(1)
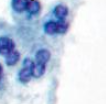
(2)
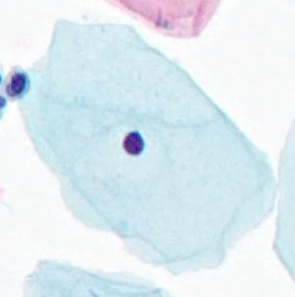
Gynecologic cytology (Pap test).
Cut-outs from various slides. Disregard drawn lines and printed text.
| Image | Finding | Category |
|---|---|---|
| 1 | neutrophil(s) | - |
| 2 | superficial squamous cell(s) | normal cellular component |